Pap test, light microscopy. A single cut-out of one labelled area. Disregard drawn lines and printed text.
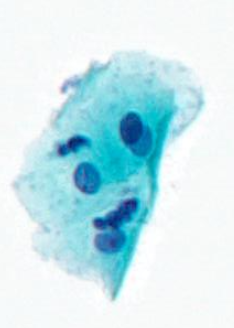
Superficial squamous cell(s). Category: normal cellular component.